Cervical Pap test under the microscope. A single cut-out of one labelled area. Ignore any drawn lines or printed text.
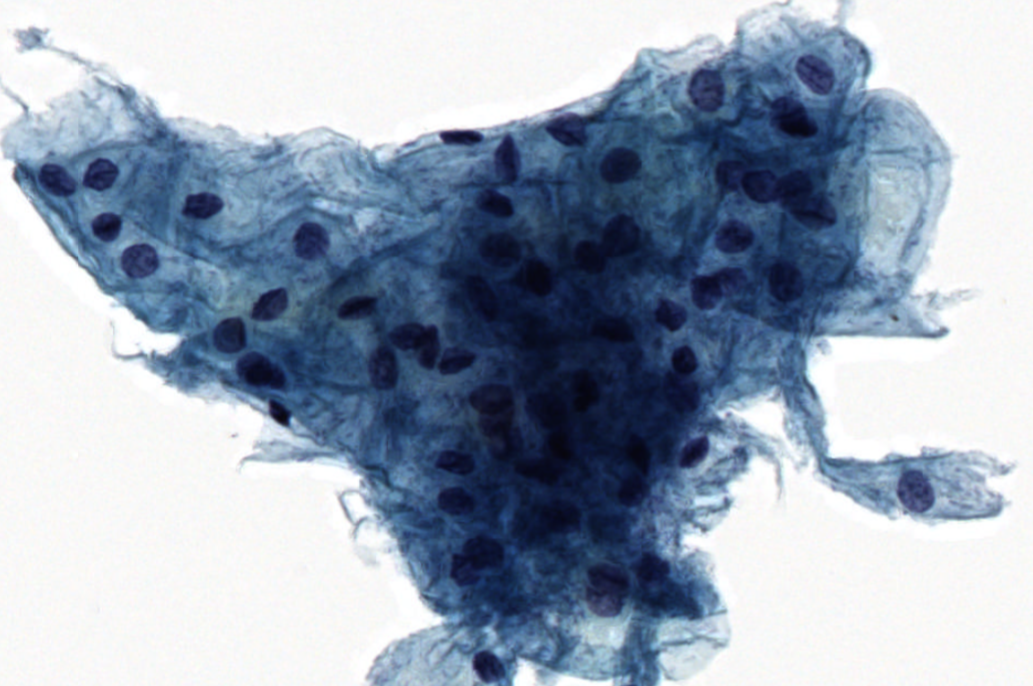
Finding: intermediate squamous cell(s)
Category: normal cellular component